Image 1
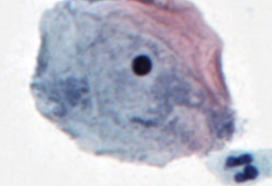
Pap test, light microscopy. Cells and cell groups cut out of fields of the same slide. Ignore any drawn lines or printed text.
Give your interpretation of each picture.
Read as superficial squamous cell(s).
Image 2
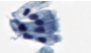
Interpretation: endocervical cell(s).
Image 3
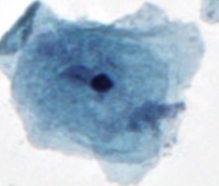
Superficial squamous cell(s).
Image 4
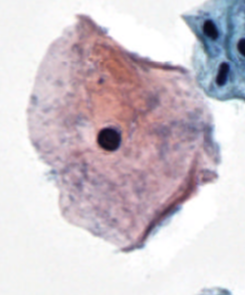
The finding here is superficial squamous cell(s).
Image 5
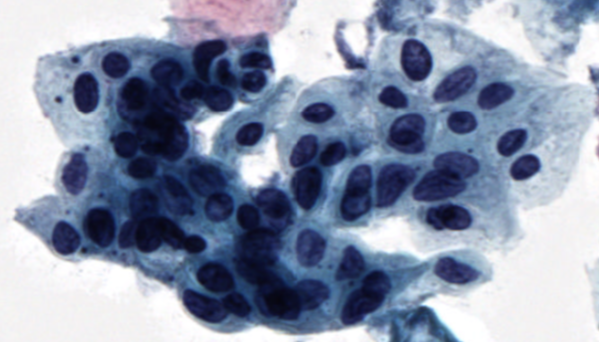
The finding here is endocervical cell(s).